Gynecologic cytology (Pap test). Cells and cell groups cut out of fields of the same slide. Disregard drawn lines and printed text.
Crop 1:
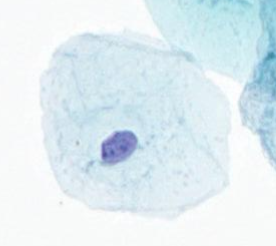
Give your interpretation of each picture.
Seen here: intermediate squamous cell(s) (category: normal cellular component).
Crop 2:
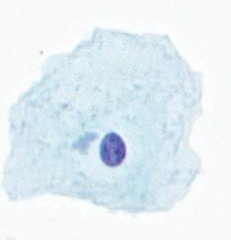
Intermediate squamous cell(s).
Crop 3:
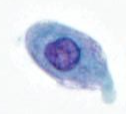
Atypical squamous cells, cannot exclude HSIL (ASC-H). Category: epithelial cell abnormality, squamous.
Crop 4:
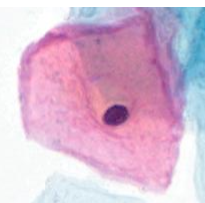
This shows superficial squamous cell(s).
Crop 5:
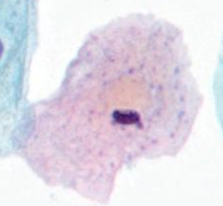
Seen here: superficial squamous cell(s) (category: normal cellular component).
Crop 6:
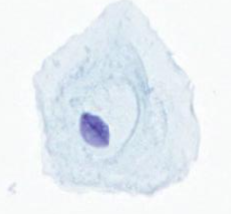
The finding here is intermediate squamous cell(s).
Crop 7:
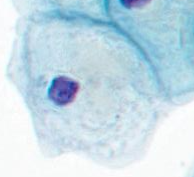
Seen here: intermediate squamous cell(s) (category: normal cellular component).
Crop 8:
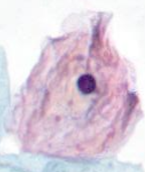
The finding here is superficial squamous cell(s).